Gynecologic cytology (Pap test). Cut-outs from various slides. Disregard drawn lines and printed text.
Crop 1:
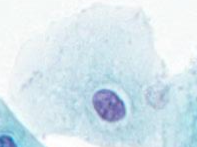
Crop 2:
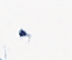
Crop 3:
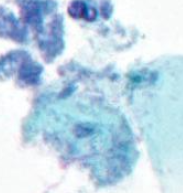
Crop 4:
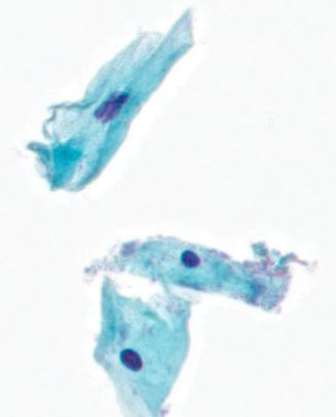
Crop 1: intermediate squamous cell(s)
Crop 2: polymorphonuclear neutrophil(s)
Crop 3: Gardnerella vaginalis (shift in flora suggestive of bacterial vaginosis)
Crop 4: intermediate squamous cell(s)